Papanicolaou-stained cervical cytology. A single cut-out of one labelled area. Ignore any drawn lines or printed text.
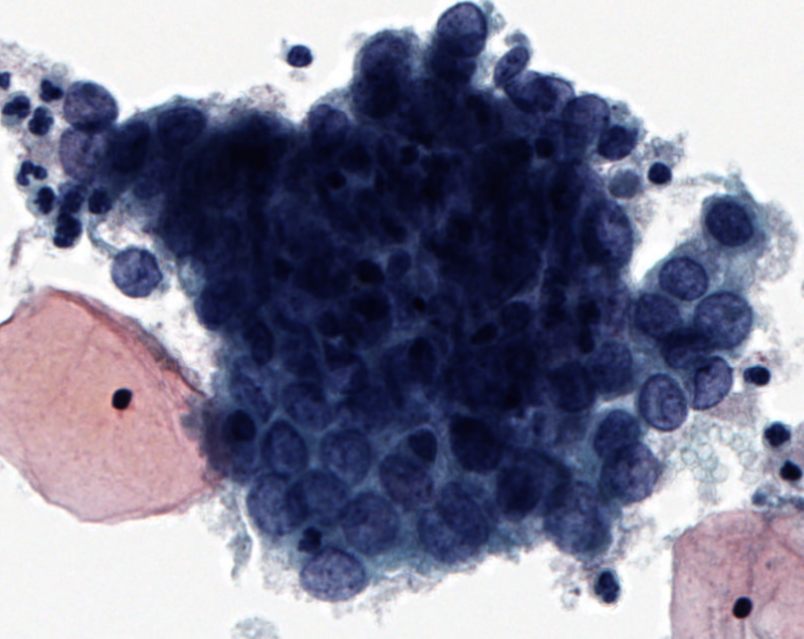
{"finding": "endometrial cells"}